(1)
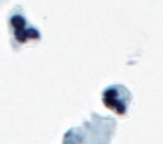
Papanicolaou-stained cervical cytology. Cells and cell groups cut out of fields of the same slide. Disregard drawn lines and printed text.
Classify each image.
This shows polymorphonuclear neutrophil(s).
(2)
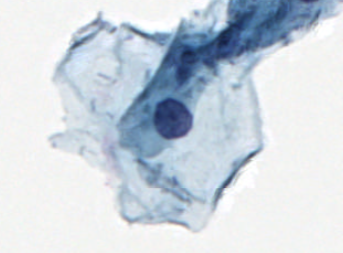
Interpretation: intermediate squamous cell(s).
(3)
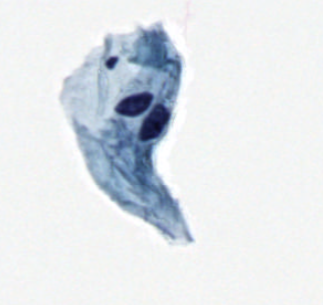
Seen here: intermediate squamous cell(s) (category: normal cellular component).